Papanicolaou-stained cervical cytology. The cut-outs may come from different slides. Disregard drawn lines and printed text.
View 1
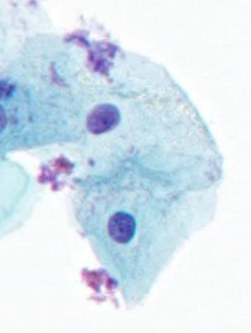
Intermediate squamous cell(s). Category: normal cellular component.
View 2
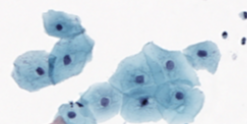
Intermediate squamous cell(s).
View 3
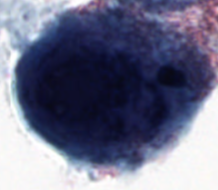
Read as cell(s) infected with herpes simplex virus (HSV).